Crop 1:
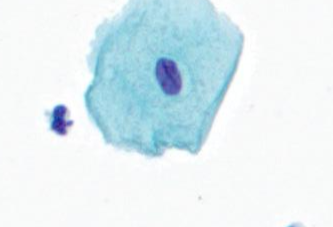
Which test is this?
Papanicolaou-stained cervical cytology.
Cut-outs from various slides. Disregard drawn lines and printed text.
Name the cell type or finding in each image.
Read as intermediate squamous cell(s).
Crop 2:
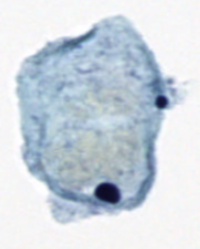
Superficial squamous cell(s). Category: normal cellular component.
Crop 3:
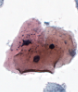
Superficial squamous cell(s). Category: normal cellular component.
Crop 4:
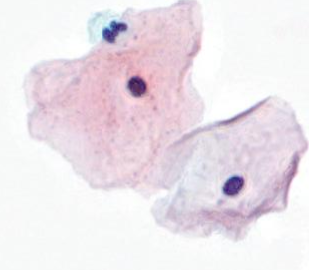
Seen here: superficial squamous cell(s) (category: normal cellular component).
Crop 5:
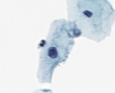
Seen here: intermediate squamous cell(s) (category: normal cellular component).